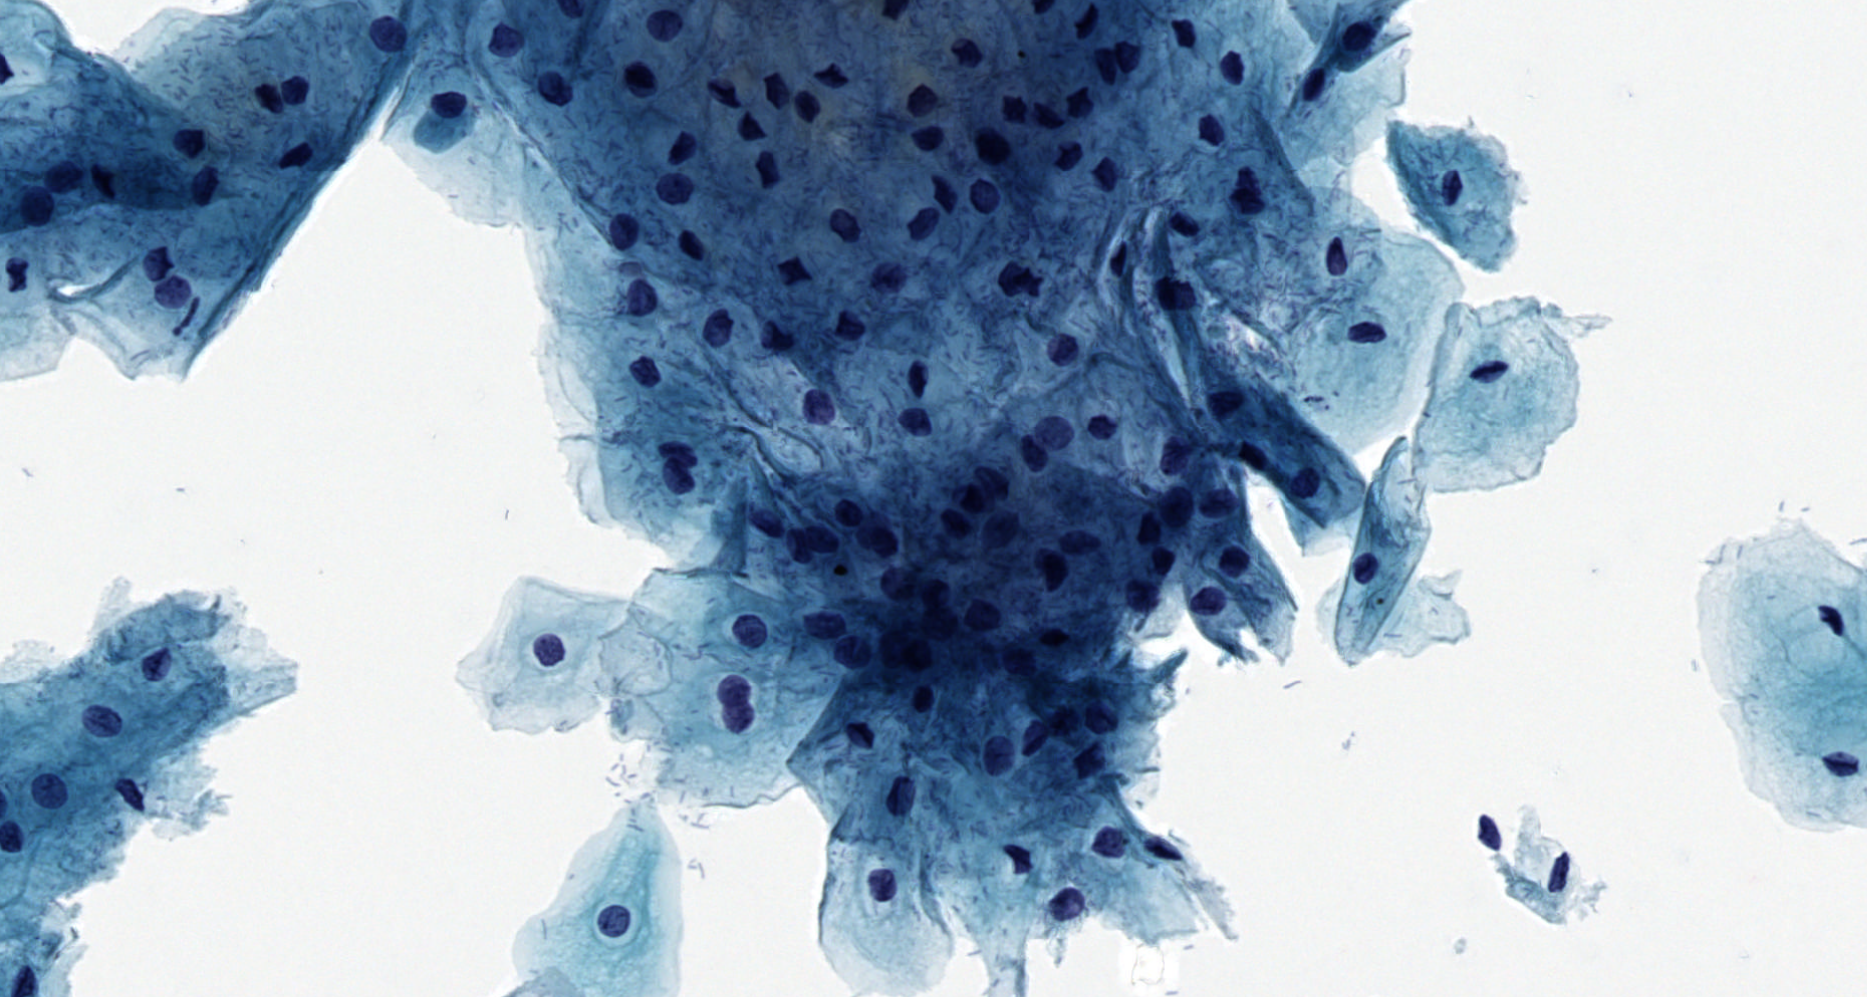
Gynecologic cytology (Pap test).
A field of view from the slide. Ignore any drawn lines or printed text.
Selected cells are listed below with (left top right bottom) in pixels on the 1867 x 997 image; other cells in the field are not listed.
Intermediate squamous cell(s) at (418 509 705 786)
Superficial squamous cell(s) at (1372 225 1664 559)